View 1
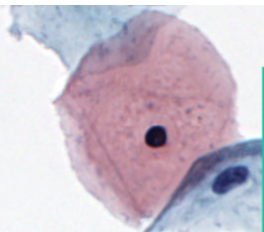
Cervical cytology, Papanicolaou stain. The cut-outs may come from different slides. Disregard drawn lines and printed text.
Finding: superficial squamous cell(s)
Category: normal cellular component
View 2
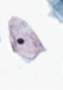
Finding: superficial squamous cell(s)
Category: normal cellular component
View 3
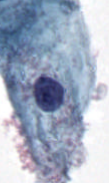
Finding: intermediate squamous cell(s)
Category: normal cellular component
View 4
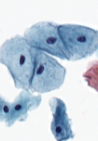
Finding: superficial squamous cell(s)
Category: normal cellular component